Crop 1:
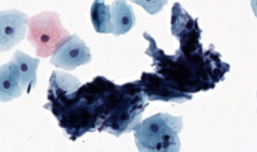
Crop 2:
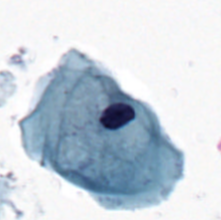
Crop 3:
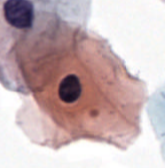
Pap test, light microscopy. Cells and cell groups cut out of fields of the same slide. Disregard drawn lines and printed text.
Crop 1: endocervical cell(s)
Crop 2: ASC-US
Crop 3: ASC-US